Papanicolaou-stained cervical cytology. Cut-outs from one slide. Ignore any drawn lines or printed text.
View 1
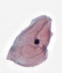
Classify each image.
Read as superficial squamous cell(s).
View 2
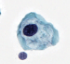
LSIL.
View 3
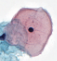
Seen here: superficial squamous cell(s) (category: normal cellular component).